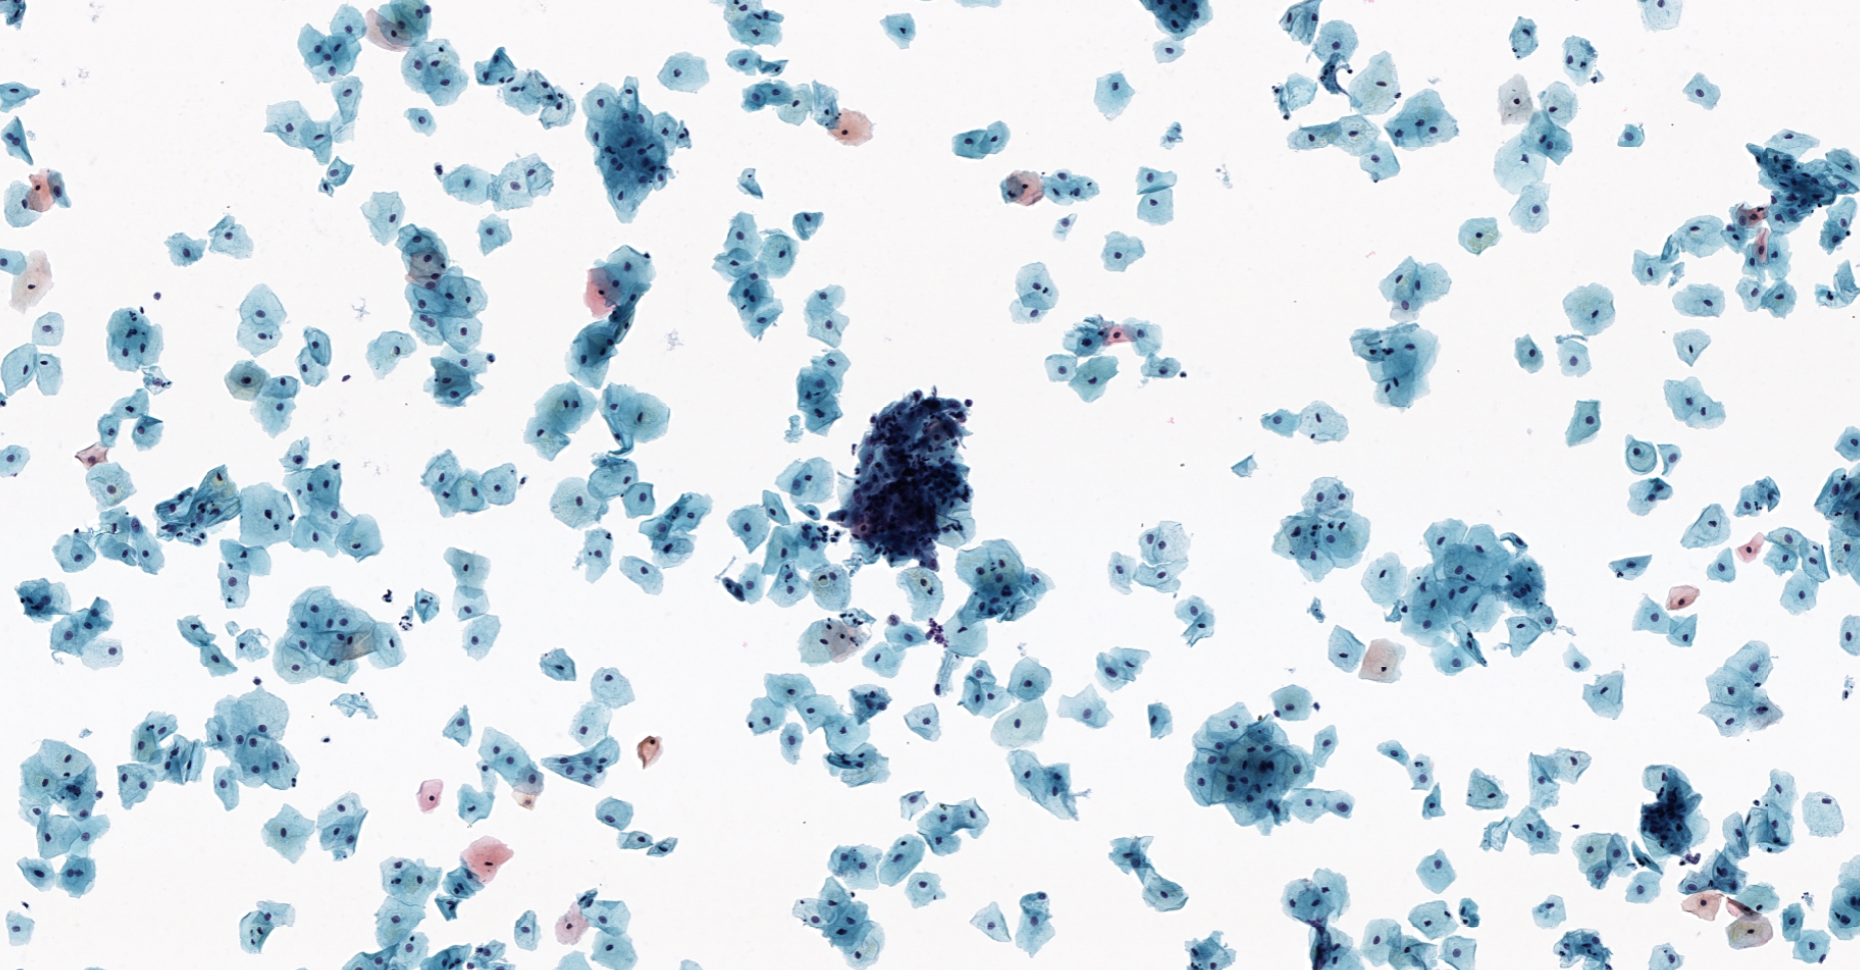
Cervical Pap test under the microscope.
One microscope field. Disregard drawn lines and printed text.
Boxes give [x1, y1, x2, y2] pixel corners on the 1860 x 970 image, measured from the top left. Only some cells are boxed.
Atypical squamous cells of undetermined significance (ASC-US) at [711, 573, 746, 605]
High-grade squamous intraepithelial lesion (HSIL) at [806, 362, 1023, 619]